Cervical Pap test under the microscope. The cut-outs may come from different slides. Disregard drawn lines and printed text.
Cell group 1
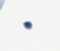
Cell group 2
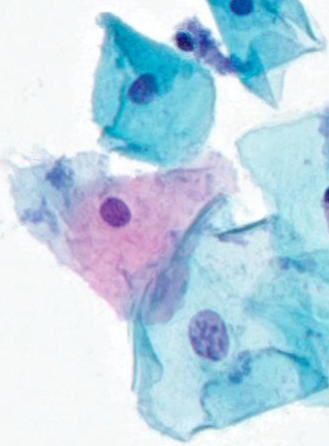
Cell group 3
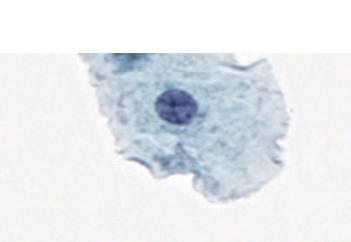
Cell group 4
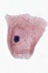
Cell group 1: Trichomonas vaginalis
Cell group 2: intermediate squamous cell(s)
Cell group 3: intermediate squamous cell(s)
Cell group 4: superficial squamous cell(s)